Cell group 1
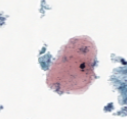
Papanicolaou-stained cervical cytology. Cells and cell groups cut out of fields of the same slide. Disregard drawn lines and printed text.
{"finding": "superficial squamous cell(s)", "category": "normal cellular component"}
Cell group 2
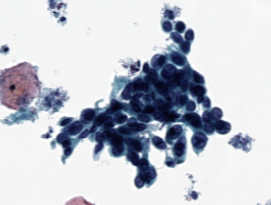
{"finding": "HSIL", "category": "epithelial cell abnormality, squamous"}
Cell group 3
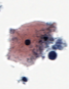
{"finding": "superficial squamous cell(s)", "category": "normal cellular component"}
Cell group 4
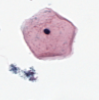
{"finding": "superficial squamous cell(s)", "category": "normal cellular component"}
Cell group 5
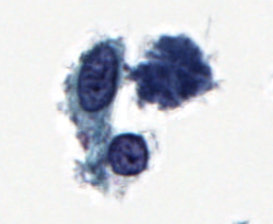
{"finding": "HSIL", "category": "epithelial cell abnormality, squamous"}
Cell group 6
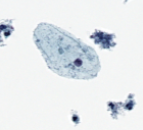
{"finding": "superficial squamous cell(s)", "category": "normal cellular component"}
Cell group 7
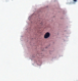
{"finding": "superficial squamous cell(s)", "category": "normal cellular component"}
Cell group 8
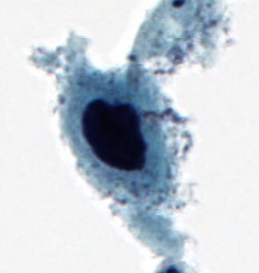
{"finding": "HSIL", "category": "epithelial cell abnormality, squamous"}